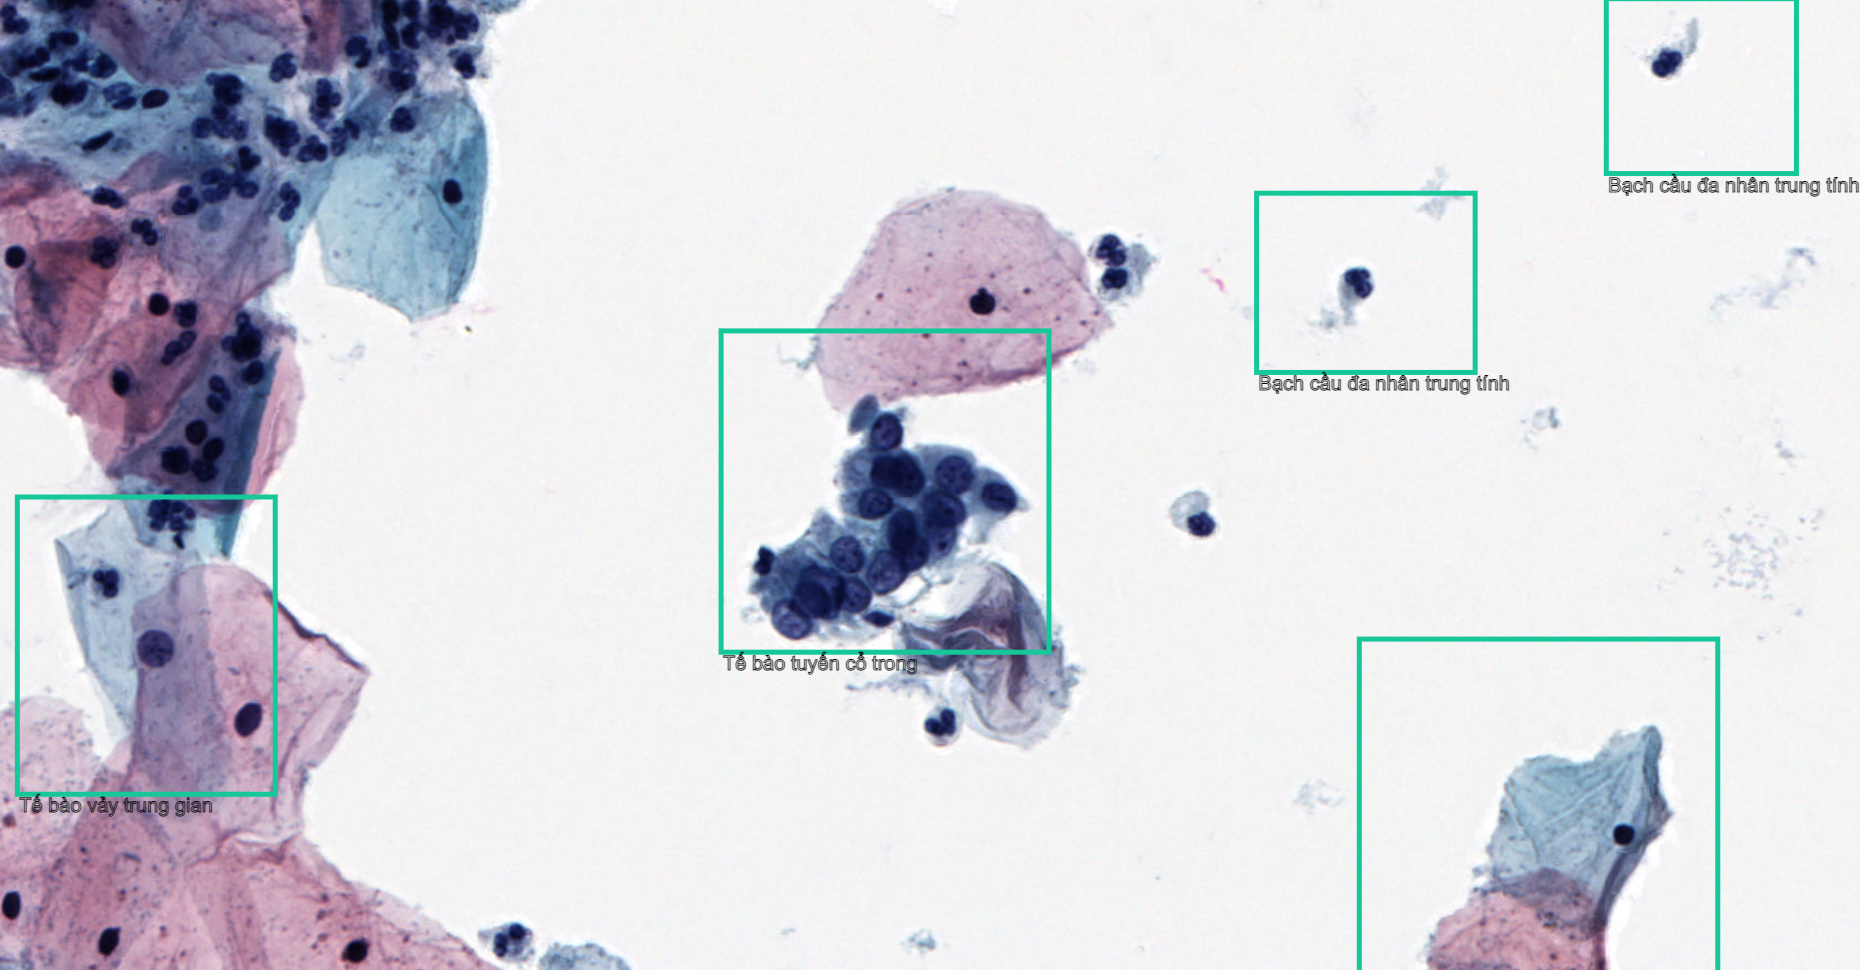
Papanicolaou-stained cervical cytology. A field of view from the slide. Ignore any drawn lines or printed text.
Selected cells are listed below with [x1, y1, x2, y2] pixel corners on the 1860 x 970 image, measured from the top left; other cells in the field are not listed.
- [118, 0, 507, 209]: neutrophil(s)
- [721, 331, 1049, 652]: endocervical cell(s)
- [892, 685, 1003, 772]: neutrophil(s)
- [1084, 211, 1167, 313]: neutrophil(s)
- [1101, 462, 1257, 558]: neutrophil(s)
- [1257, 193, 1475, 372]: neutrophil(s)
- [1359, 639, 1718, 970]: superficial squamous cell(s)
- [1606, 0, 1796, 174]: neutrophil(s)